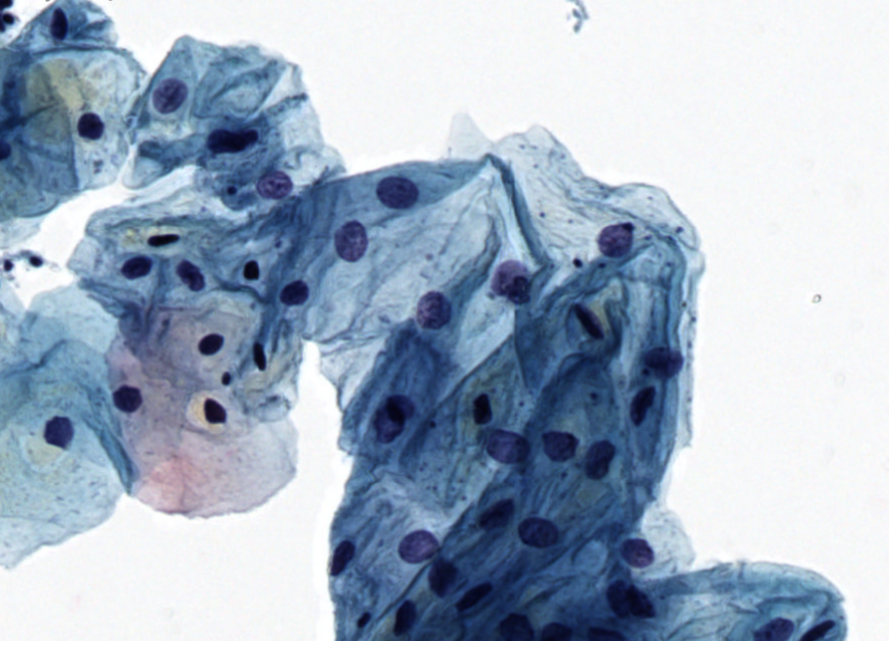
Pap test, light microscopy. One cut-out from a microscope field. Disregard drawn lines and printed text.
This shows intermediate squamous cell(s).